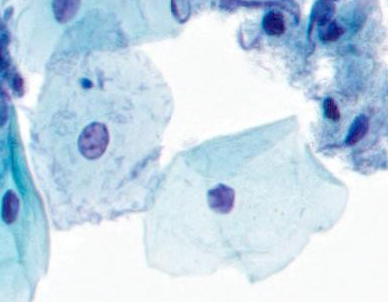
Papanicolaou-stained cervical cytology.
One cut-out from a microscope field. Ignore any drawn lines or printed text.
Read as intermediate squamous cell(s).